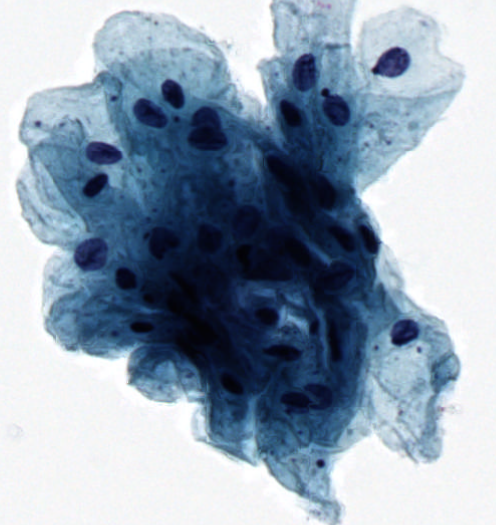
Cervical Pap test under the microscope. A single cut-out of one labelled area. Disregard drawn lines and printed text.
Interpretation: intermediate squamous cell(s).